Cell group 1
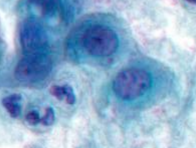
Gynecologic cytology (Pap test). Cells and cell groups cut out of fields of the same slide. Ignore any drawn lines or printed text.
Finding: squamous metaplasia
Category: non-neoplastic finding
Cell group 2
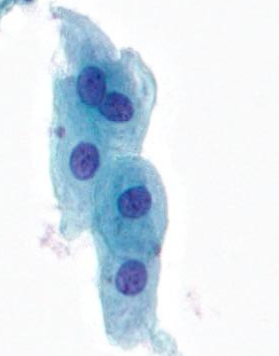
Finding: squamous metaplasia
Category: non-neoplastic finding
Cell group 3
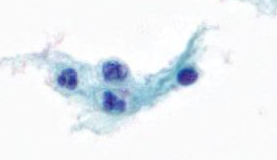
Finding: polymorphonuclear neutrophil(s)